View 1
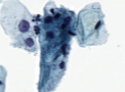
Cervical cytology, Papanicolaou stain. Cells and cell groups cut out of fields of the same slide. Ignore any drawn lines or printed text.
Finding: intermediate squamous cell(s)
Category: normal cellular component
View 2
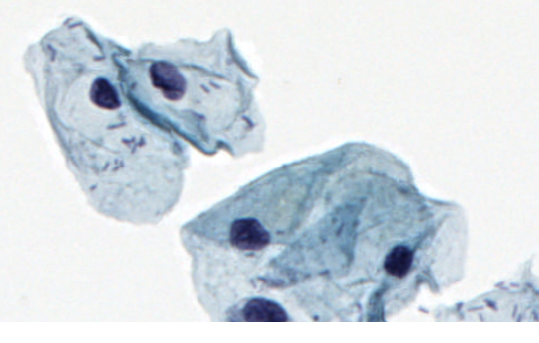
Finding: intermediate squamous cell(s)
Category: normal cellular component
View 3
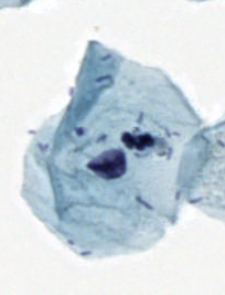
Finding: intermediate squamous cell(s)
Category: normal cellular component